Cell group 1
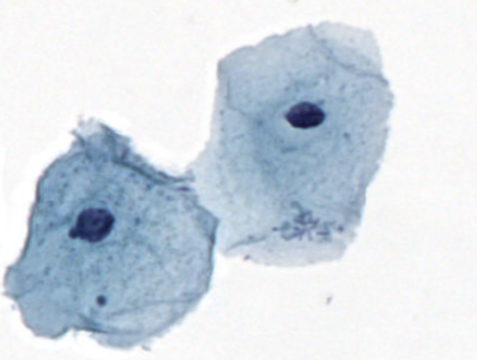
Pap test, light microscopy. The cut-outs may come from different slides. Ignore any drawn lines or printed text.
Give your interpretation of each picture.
Intermediate squamous cell(s).
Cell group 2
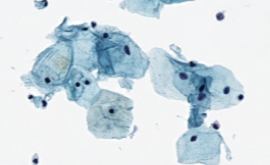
The finding here is intermediate squamous cell(s).